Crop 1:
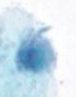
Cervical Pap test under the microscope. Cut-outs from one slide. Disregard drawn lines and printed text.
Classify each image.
The finding here is Trichomonas vaginalis.
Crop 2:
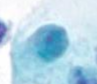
Trichomonas vaginalis.
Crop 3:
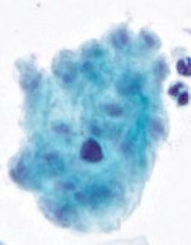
Trichomonas vaginalis.
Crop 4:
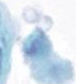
Read as Trichomonas vaginalis.
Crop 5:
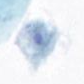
Interpretation: Trichomonas vaginalis.
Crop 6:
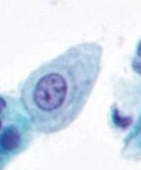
Seen here: squamous metaplasia (category: non-neoplastic finding).